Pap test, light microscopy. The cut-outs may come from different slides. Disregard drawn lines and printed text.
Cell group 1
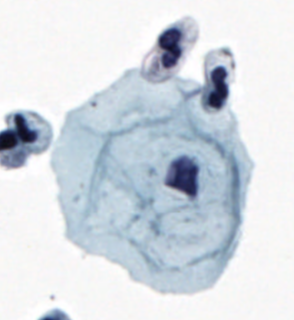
This shows superficial squamous cell(s).
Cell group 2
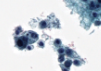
Interpretation: atypical squamous cells, cannot exclude HSIL (ASC-H).
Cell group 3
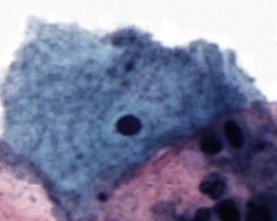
Superficial squamous cell(s).
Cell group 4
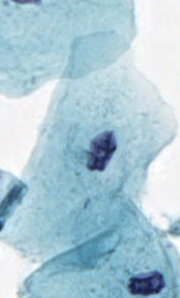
Read as intermediate squamous cell(s).